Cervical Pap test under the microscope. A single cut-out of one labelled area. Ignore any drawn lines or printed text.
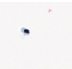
Interpretation: polymorphonuclear neutrophil(s).